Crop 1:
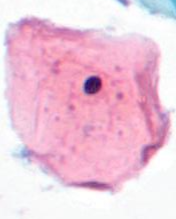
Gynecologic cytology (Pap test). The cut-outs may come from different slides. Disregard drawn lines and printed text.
Superficial squamous cell(s). Category: normal cellular component.
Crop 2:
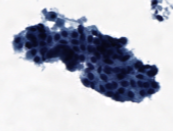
Parabasal cell(s).
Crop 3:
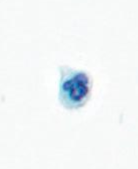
Interpretation: polymorphonuclear neutrophil(s).